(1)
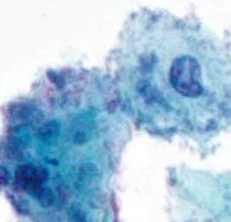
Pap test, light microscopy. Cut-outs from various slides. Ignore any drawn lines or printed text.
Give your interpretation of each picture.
Interpretation: atypical squamous cells of undetermined significance (ASC-US).
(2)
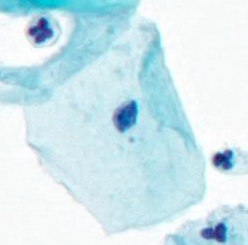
This shows intermediate squamous cell(s).